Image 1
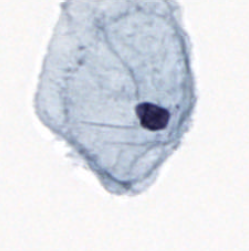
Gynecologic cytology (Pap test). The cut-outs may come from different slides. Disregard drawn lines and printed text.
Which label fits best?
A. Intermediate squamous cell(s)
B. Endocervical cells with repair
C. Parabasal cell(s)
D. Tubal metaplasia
A. Intermediate squamous cell(s)
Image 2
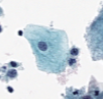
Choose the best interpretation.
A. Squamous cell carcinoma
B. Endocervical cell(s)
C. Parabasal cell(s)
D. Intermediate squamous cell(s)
D. Intermediate squamous cell(s)
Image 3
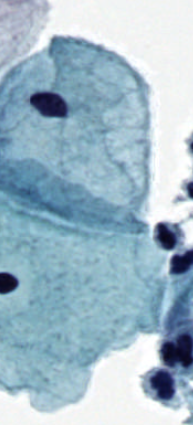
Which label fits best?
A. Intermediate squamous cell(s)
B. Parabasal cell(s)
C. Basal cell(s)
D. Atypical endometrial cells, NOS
A. Intermediate squamous cell(s)